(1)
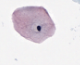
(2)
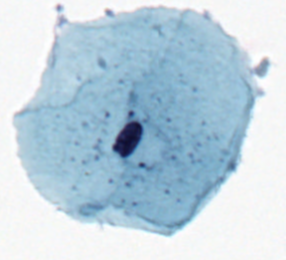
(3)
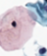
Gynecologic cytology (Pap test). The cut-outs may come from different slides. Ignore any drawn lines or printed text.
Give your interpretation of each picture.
Image 1: superficial squamous cell(s)
Image 2: intermediate squamous cell(s)
Image 3: superficial squamous cell(s)